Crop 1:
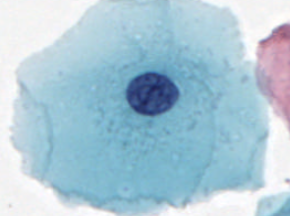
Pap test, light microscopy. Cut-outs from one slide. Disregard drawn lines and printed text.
Finding: intermediate squamous cell(s)
Category: normal cellular component
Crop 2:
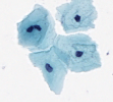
Finding: intermediate squamous cell(s)
Category: normal cellular component
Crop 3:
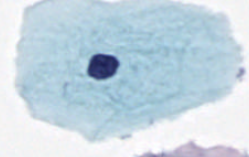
Finding: intermediate squamous cell(s)
Category: normal cellular component
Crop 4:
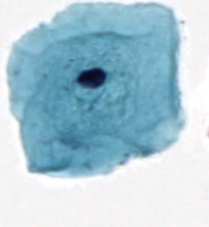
Finding: intermediate squamous cell(s)
Category: normal cellular component
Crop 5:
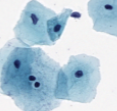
Finding: intermediate squamous cell(s)
Category: normal cellular component
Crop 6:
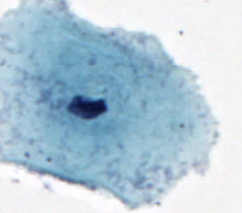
Finding: intermediate squamous cell(s)
Category: normal cellular component
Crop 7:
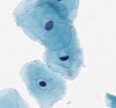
Finding: intermediate squamous cell(s)
Category: normal cellular component
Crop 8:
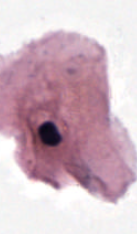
Finding: superficial squamous cell(s)
Category: normal cellular component